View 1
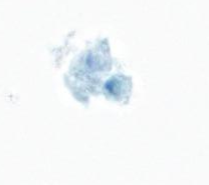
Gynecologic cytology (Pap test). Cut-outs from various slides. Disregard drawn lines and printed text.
Finding: Trichomonas vaginalis
Category: organism
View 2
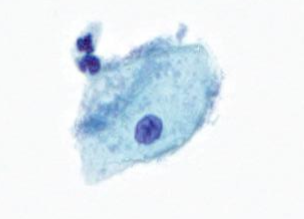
Finding: intermediate squamous cell(s)
Category: normal cellular component
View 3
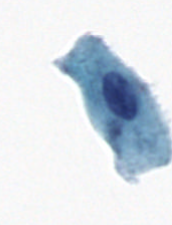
Finding: endocervical cell(s)
Category: normal cellular component
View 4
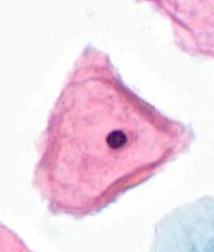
Finding: superficial squamous cell(s)
Category: normal cellular component
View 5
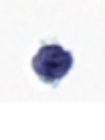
Finding: histiocyte(s)